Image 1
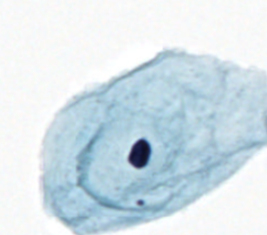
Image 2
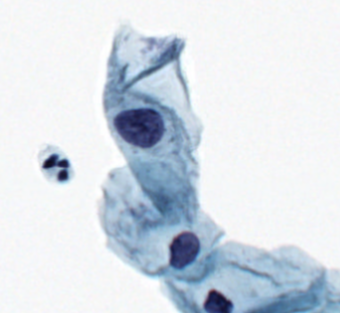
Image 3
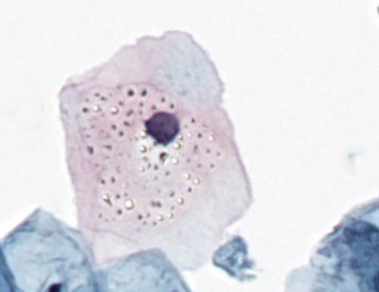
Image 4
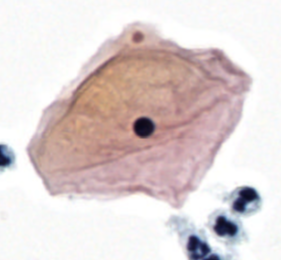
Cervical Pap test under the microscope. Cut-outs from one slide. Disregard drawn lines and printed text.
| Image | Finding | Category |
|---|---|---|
| 1 | superficial squamous cell(s) | normal cellular component |
| 2 | ASC-US | epithelial cell abnormality, squamous |
| 3 | intermediate squamous cell(s) | normal cellular component |
| 4 | superficial squamous cell(s) | normal cellular component |